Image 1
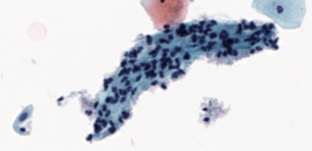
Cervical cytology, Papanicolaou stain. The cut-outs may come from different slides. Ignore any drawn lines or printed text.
Interpretation: neutrophil(s).
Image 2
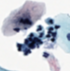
Neutrophil(s).
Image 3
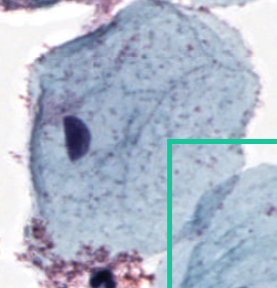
The finding here is intermediate squamous cell(s).
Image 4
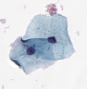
Seen here: intermediate squamous cell(s) (category: normal cellular component).